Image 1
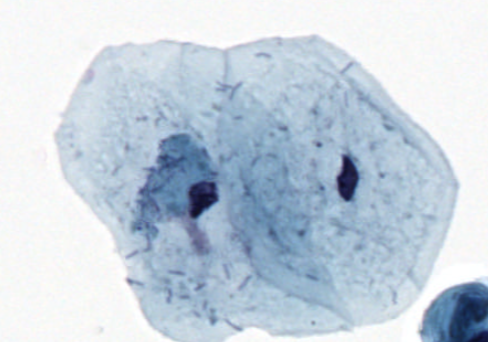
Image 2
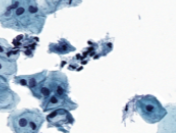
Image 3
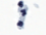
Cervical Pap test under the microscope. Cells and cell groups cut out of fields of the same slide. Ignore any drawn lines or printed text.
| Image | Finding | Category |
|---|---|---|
| 1 | intermediate squamous cell(s) | normal cellular component |
| 2 | neutrophil(s) | - |
| 3 | neutrophil(s) | - |